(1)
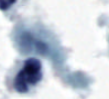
Gynecologic cytology (Pap test).
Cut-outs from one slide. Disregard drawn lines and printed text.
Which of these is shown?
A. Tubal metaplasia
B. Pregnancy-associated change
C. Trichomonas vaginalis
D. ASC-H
C. Trichomonas vaginalis
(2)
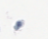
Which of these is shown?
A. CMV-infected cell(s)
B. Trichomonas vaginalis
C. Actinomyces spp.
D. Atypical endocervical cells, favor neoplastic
B. Trichomonas vaginalis
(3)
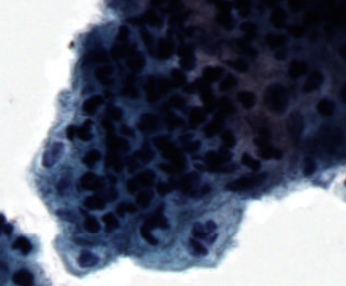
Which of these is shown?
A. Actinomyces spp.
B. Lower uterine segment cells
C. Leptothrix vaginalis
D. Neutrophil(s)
D. Neutrophil(s)